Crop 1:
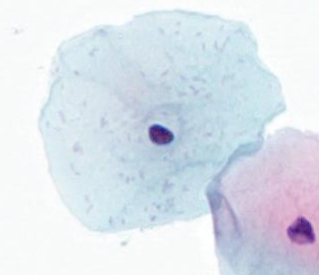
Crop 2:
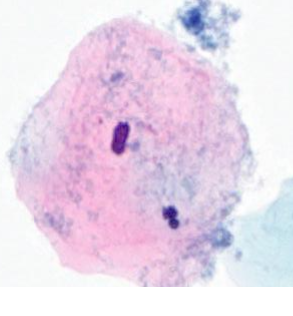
Cervical Pap test under the microscope.
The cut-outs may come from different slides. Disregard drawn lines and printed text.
Crop 1: superficial squamous cell(s)
Crop 2: superficial squamous cell(s)